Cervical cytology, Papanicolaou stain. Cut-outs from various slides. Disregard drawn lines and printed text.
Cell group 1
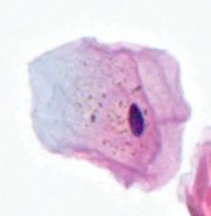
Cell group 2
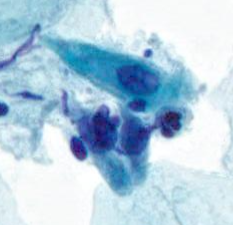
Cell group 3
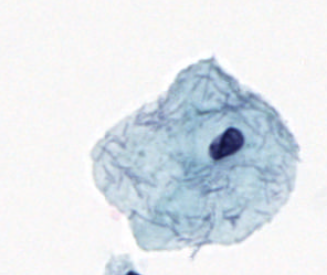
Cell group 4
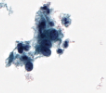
Cell group 1: superficial squamous cell(s)
Cell group 2: squamous metaplasia
Cell group 3: intermediate squamous cell(s)
Cell group 4: ASC-H